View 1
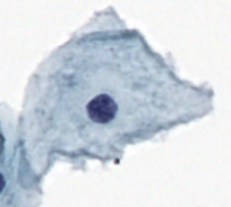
Pap test, light microscopy.
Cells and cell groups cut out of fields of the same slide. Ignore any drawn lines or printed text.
The finding here is intermediate squamous cell(s).
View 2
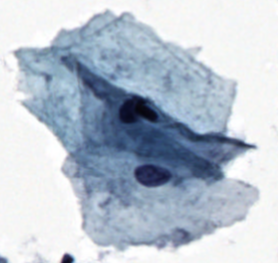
Read as intermediate squamous cell(s).